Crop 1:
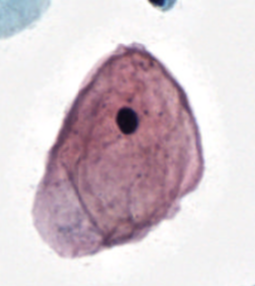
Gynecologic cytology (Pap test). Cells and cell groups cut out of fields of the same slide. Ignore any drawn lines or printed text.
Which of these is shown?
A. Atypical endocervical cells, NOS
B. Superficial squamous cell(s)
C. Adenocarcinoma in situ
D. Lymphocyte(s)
B. Superficial squamous cell(s)
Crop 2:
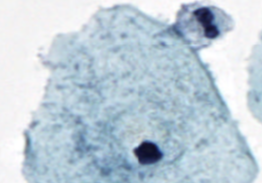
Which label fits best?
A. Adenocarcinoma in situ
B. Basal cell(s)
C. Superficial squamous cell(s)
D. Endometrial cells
C. Superficial squamous cell(s)